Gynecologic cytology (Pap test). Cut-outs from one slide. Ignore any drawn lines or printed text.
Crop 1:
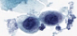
Finding: HSIL
Category: epithelial cell abnormality, squamous
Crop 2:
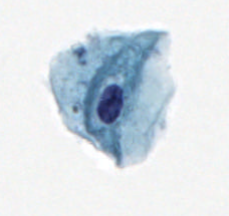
Finding: intermediate squamous cell(s)
Category: normal cellular component
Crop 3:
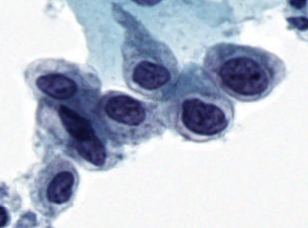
Finding: HSIL
Category: epithelial cell abnormality, squamous
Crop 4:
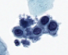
Finding: HSIL
Category: epithelial cell abnormality, squamous
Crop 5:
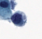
Finding: HSIL
Category: epithelial cell abnormality, squamous